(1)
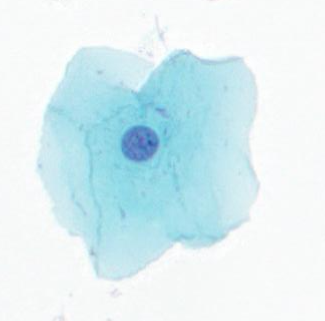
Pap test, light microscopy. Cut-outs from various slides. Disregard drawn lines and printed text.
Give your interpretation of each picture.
Interpretation: intermediate squamous cell(s).
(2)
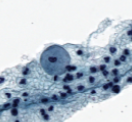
Seen here: parabasal cell(s) (category: normal cellular component).
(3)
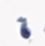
Interpretation: endocervical cell(s).
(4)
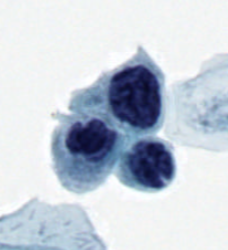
This shows high-grade squamous intraepithelial lesion (HSIL).
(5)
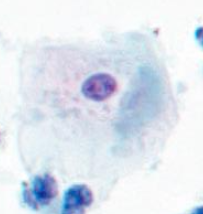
Superficial squamous cell(s). Category: normal cellular component.